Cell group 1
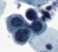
Pap test, light microscopy.
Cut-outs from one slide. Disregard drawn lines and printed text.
The finding here is atypical squamous cells, cannot exclude HSIL (ASC-H).
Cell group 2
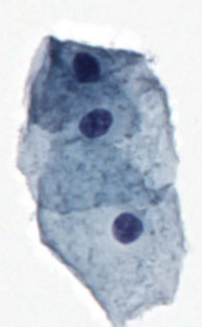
The finding here is intermediate squamous cell(s).